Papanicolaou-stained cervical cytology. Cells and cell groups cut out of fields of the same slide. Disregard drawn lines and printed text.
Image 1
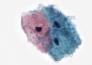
Superficial squamous cell(s). Category: normal cellular component.
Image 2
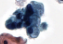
Endocervical cell(s). Category: normal cellular component.
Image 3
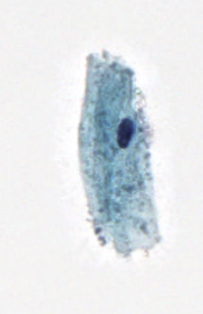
Read as superficial squamous cell(s).
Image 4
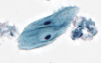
Read as superficial squamous cell(s).